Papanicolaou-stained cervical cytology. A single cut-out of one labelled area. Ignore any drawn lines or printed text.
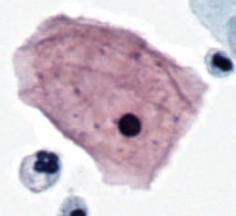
This shows superficial squamous cell(s).